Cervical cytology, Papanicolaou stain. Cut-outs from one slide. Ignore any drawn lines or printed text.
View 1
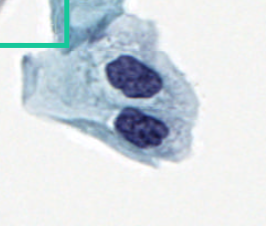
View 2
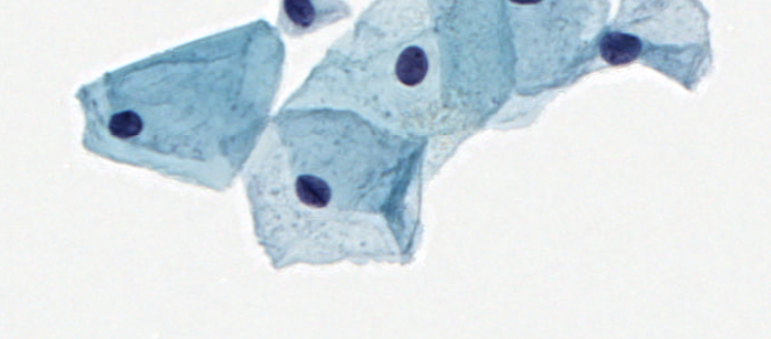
{"view_1": "LSIL", "view_2": "intermediate squamous cell(s)"}